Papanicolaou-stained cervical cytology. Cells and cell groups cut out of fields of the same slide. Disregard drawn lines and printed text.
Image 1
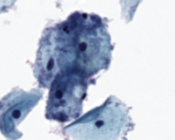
Gardnerella vaginalis (shift in flora suggestive of bacterial vaginosis). Category: organism.
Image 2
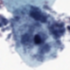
Read as Gardnerella vaginalis (shift in flora suggestive of bacterial vaginosis).
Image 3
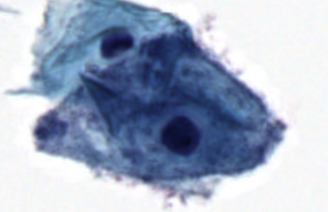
Gardnerella vaginalis (shift in flora suggestive of bacterial vaginosis).
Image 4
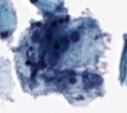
Interpretation: Gardnerella vaginalis (shift in flora suggestive of bacterial vaginosis).
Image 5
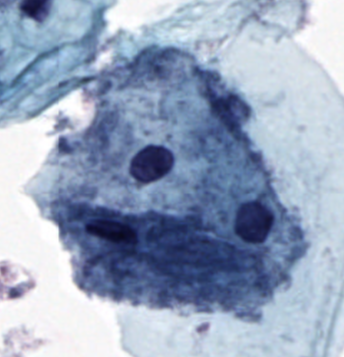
The finding here is Gardnerella vaginalis (shift in flora suggestive of bacterial vaginosis).
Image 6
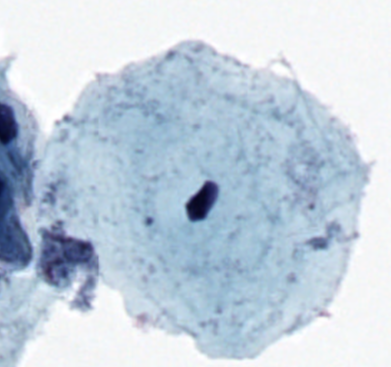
Seen here: superficial squamous cell(s) (category: normal cellular component).
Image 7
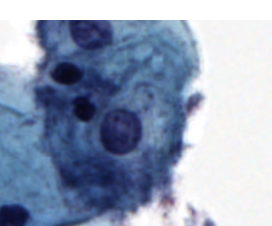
Seen here: ASC-US (category: epithelial cell abnormality, squamous).
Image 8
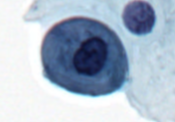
Squamous metaplasia.